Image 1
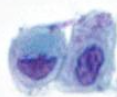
Cervical Pap test under the microscope.
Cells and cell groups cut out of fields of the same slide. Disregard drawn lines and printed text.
Finding: squamous metaplasia
Category: non-neoplastic finding
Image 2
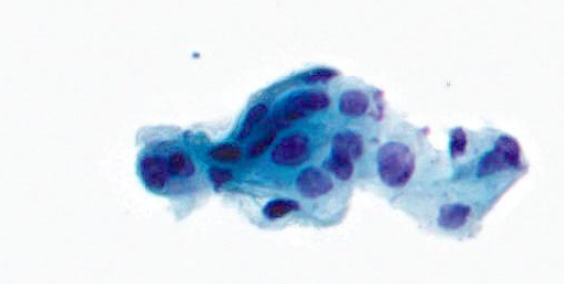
Finding: HSIL
Category: epithelial cell abnormality, squamous
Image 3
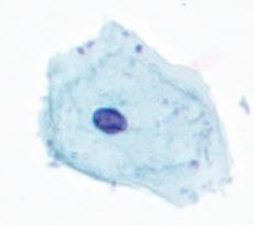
Finding: superficial squamous cell(s)
Category: normal cellular component
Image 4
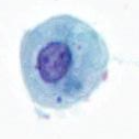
Finding: squamous metaplasia
Category: non-neoplastic finding
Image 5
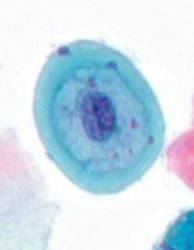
Finding: ASC-US
Category: epithelial cell abnormality, squamous